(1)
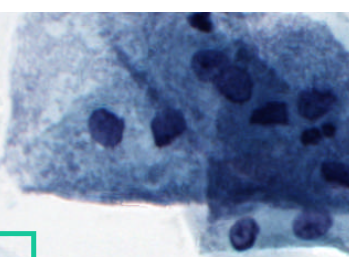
Pap test, light microscopy.
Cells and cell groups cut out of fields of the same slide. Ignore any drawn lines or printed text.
Finding: shift in flora suggestive of bacterial vaginosis
Category: organism
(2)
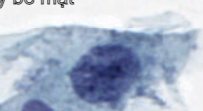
Finding: parabasal cell(s)
Category: normal cellular component
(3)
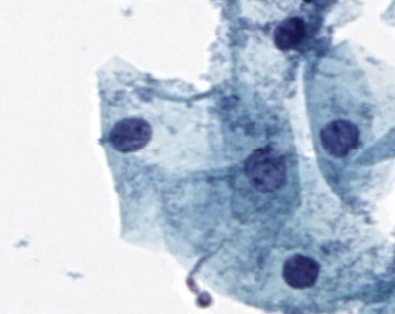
Finding: Candida spp.
Category: organism